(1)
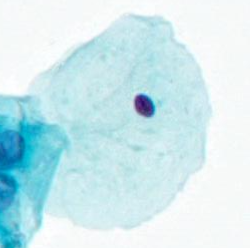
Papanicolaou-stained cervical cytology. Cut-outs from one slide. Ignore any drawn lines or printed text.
Read as superficial squamous cell(s).
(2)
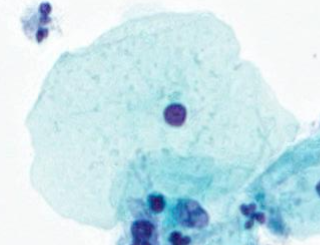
Interpretation: superficial squamous cell(s).
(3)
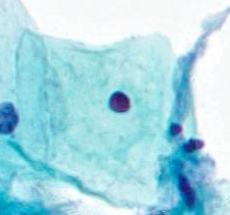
Interpretation: superficial squamous cell(s).
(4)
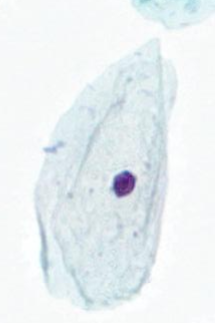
Read as superficial squamous cell(s).
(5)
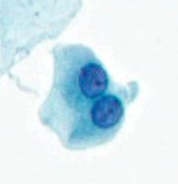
Interpretation: squamous metaplasia.
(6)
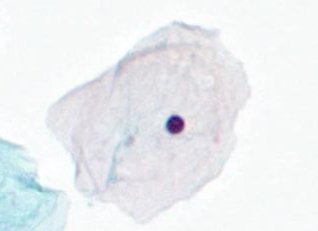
Read as superficial squamous cell(s).
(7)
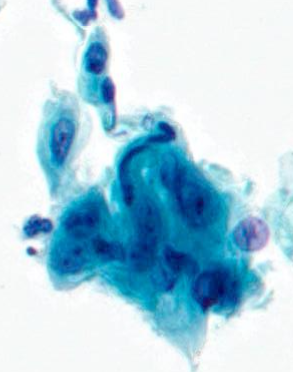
Read as LSIL.
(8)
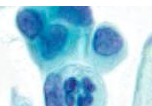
Seen here: HSIL (category: epithelial cell abnormality, squamous).